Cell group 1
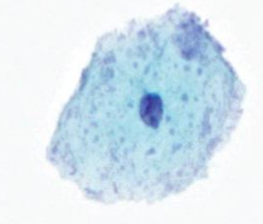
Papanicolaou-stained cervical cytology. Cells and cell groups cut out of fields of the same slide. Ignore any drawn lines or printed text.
This shows intermediate squamous cell(s).
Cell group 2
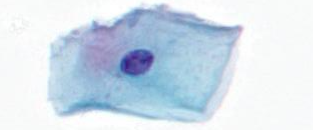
Interpretation: intermediate squamous cell(s).
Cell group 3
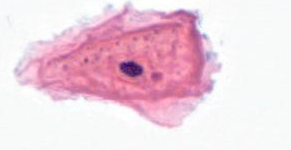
Interpretation: superficial squamous cell(s).
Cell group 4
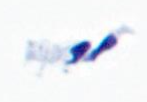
The finding here is endocervical cell(s).
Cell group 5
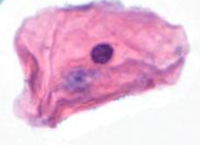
Interpretation: superficial squamous cell(s).